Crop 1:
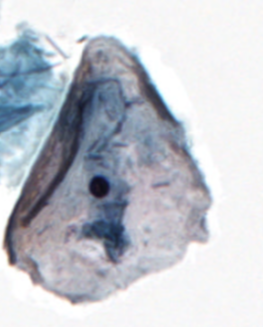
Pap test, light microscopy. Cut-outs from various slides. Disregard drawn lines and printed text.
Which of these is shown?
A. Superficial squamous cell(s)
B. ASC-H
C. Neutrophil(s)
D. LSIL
A. Superficial squamous cell(s)
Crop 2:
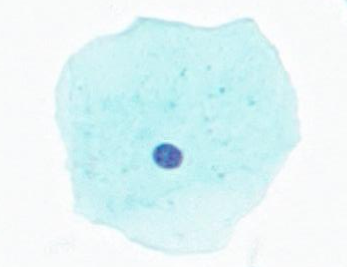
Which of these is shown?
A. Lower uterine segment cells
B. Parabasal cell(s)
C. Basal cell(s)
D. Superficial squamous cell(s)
D. Superficial squamous cell(s)